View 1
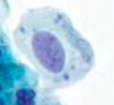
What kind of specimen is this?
Papanicolaou-stained cervical cytology.
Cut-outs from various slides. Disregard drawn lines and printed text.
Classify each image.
Read as HSIL.
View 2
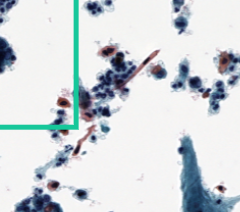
The finding here is squamous cell carcinoma.
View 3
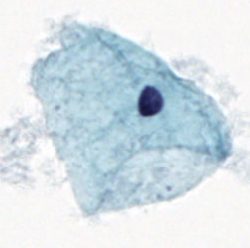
Intermediate squamous cell(s). Category: normal cellular component.
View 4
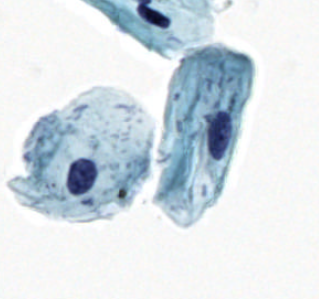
Interpretation: intermediate squamous cell(s).
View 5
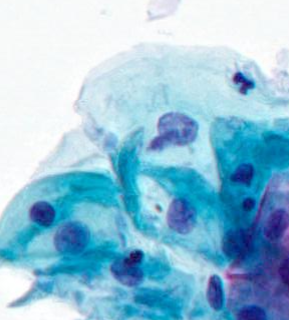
Interpretation: ASC-US.
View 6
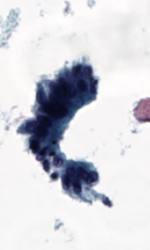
The finding here is atypical endocervical cells, favor neoplastic.
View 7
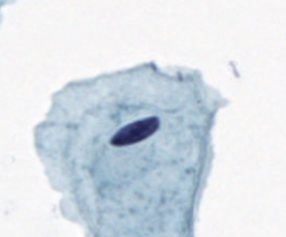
Read as intermediate squamous cell(s).
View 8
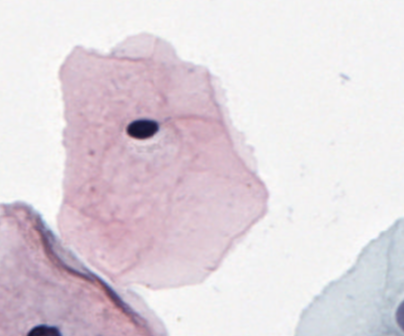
Interpretation: superficial squamous cell(s).